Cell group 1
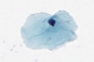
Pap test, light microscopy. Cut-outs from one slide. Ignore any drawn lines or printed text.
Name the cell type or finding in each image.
Seen here: superficial squamous cell(s) (category: normal cellular component).
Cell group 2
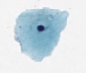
The finding here is intermediate squamous cell(s).